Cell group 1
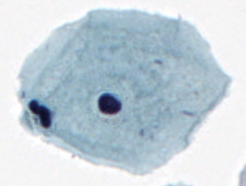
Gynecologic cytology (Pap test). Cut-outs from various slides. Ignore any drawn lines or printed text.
{"finding": "superficial squamous cell(s)", "category": "normal cellular component"}
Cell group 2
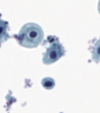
{"finding": "parabasal cell(s)", "category": "normal cellular component"}
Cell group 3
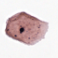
{"finding": "superficial squamous cell(s)", "category": "normal cellular component"}
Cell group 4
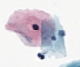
{"finding": "superficial squamous cell(s)", "category": "normal cellular component"}
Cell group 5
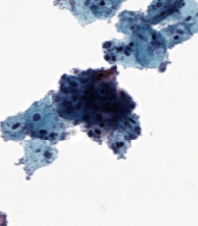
{"finding": "Gardnerella vaginalis", "category": "organism"}